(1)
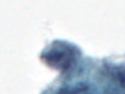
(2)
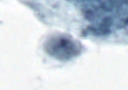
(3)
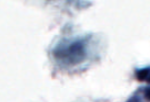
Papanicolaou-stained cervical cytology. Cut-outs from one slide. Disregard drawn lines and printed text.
Image 1: Trichomonas vaginalis
Image 2: Trichomonas vaginalis
Image 3: Trichomonas vaginalis